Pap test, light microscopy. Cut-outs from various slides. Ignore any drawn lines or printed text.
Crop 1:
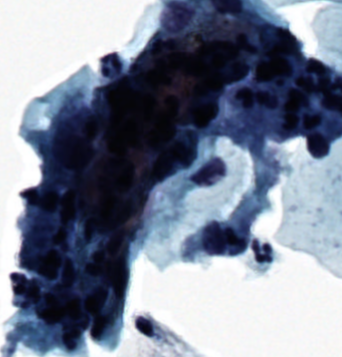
{"finding": "neutrophil(s)"}
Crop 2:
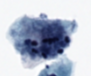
{"finding": "Gardnerella vaginalis", "category": "organism"}
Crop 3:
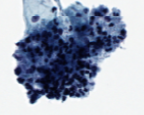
{"finding": "neutrophil(s)"}
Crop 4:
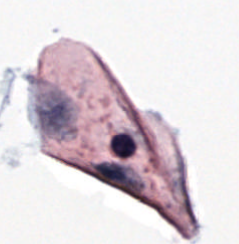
{"finding": "superficial squamous cell(s)", "category": "normal cellular component"}
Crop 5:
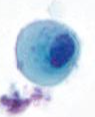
{"finding": "parabasal cell(s)", "category": "normal cellular component"}